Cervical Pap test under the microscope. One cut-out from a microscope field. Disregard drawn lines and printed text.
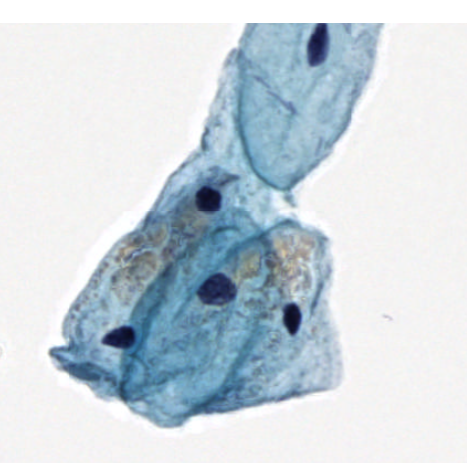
Superficial squamous cell(s). Category: normal cellular component.